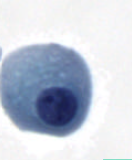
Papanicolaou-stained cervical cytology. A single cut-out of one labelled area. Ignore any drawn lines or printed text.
Finding: parabasal cell(s)
Category: normal cellular component